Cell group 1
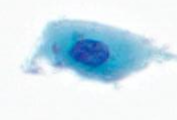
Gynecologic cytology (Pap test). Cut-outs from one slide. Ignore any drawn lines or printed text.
{"finding": "squamous metaplasia", "category": "non-neoplastic finding"}
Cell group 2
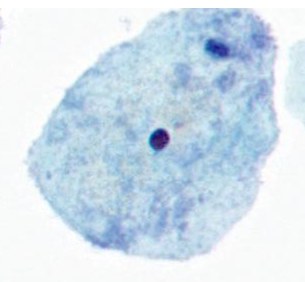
{"finding": "Gardnerella vaginalis", "category": "organism"}
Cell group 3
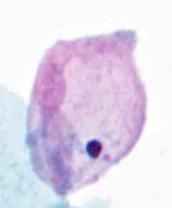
{"finding": "superficial squamous cell(s)", "category": "normal cellular component"}
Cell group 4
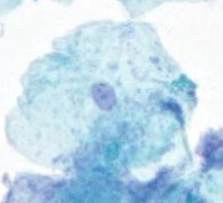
{"finding": "intermediate squamous cell(s)", "category": "normal cellular component"}
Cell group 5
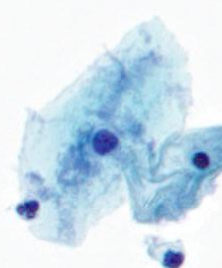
{"finding": "intermediate squamous cell(s)", "category": "normal cellular component"}
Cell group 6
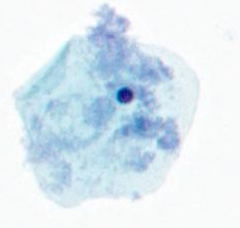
{"finding": "Gardnerella vaginalis", "category": "organism"}